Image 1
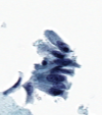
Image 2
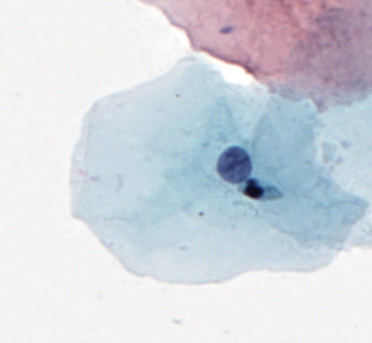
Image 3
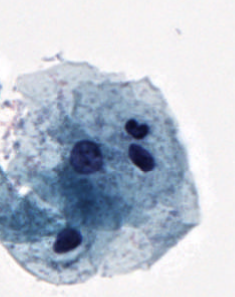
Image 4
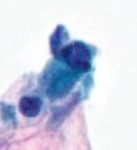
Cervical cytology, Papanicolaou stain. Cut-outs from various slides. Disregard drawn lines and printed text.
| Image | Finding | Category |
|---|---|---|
| 1 | atypical endocervical cells, favor neoplastic | epithelial cell abnormality, glandular |
| 2 | intermediate squamous cell(s) | normal cellular component |
| 3 | intermediate squamous cell(s) | normal cellular component |
| 4 | endocervical glandular cell(s) | normal cellular component |